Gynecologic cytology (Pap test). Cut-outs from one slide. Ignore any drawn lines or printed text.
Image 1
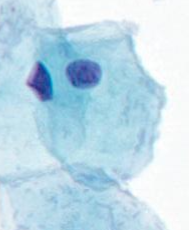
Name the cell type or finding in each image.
This shows intermediate squamous cell(s).
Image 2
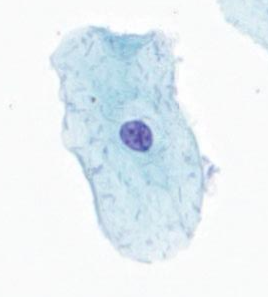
The finding here is intermediate squamous cell(s).
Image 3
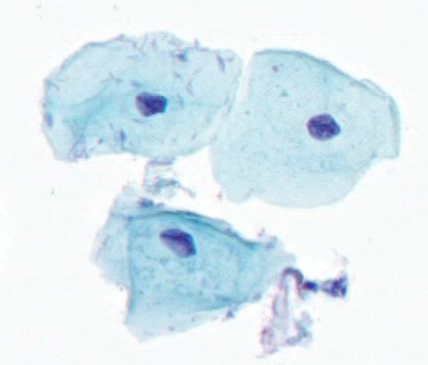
Seen here: intermediate squamous cell(s) (category: normal cellular component).
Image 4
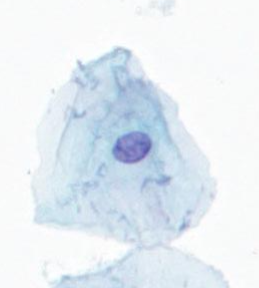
Interpretation: intermediate squamous cell(s).
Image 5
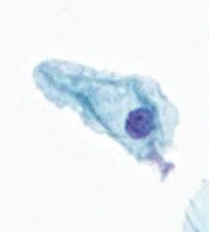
The finding here is intermediate squamous cell(s).
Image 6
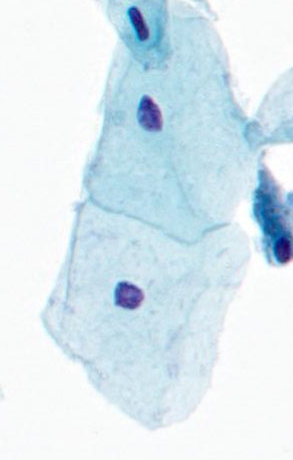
Seen here: intermediate squamous cell(s) (category: normal cellular component).